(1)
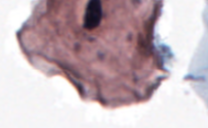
Papanicolaou-stained cervical cytology.
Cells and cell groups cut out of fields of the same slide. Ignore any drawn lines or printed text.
Seen here: superficial squamous cell(s) (category: normal cellular component).
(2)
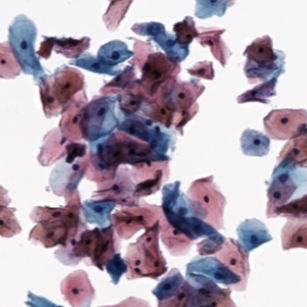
This shows fungal organisms morphologically consistent with Candida spp.
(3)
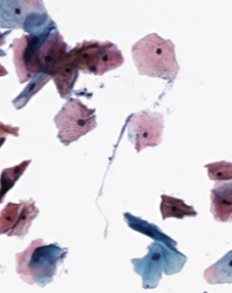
This shows fungal organisms morphologically consistent with Candida spp.
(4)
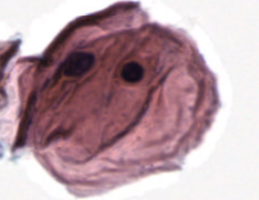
Read as superficial squamous cell(s).
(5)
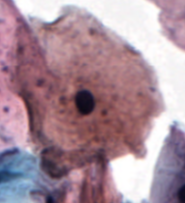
Superficial squamous cell(s).
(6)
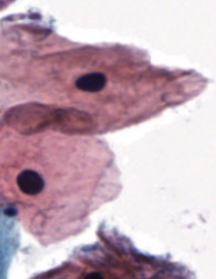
This shows superficial squamous cell(s).